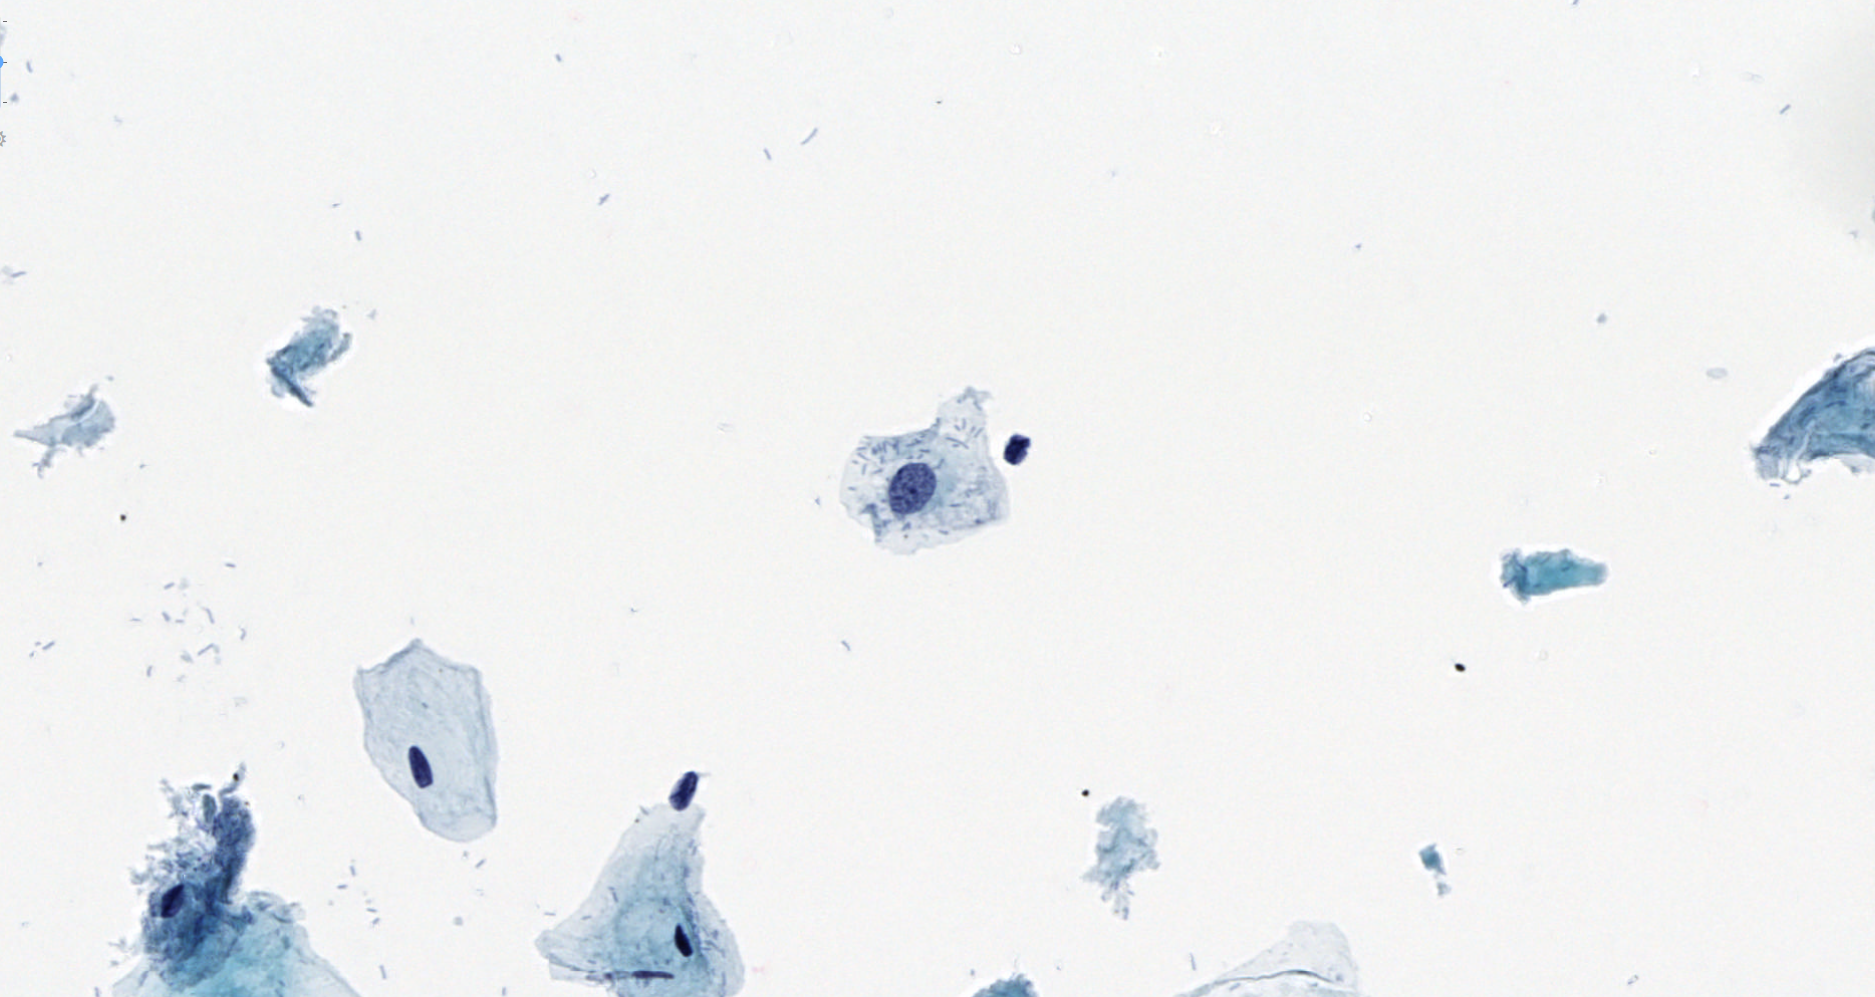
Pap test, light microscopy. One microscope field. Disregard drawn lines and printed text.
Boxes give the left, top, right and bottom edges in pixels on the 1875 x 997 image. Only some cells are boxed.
- left=310, top=611, right=558, bottom=884: intermediate squamous cell(s)
- left=812, top=352, right=1047, bottom=568: intermediate squamous cell(s)